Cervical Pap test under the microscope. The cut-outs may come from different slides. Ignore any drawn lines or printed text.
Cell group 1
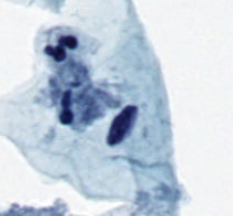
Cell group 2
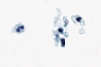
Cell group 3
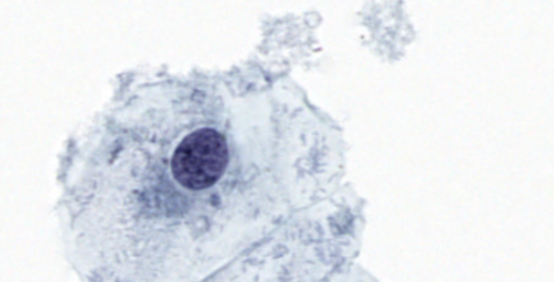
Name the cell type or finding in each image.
Cell group 1: superficial squamous cell(s)
Cell group 2: polymorphonuclear neutrophil(s)
Cell group 3: atypical squamous cells of undetermined significance (ASC-US)